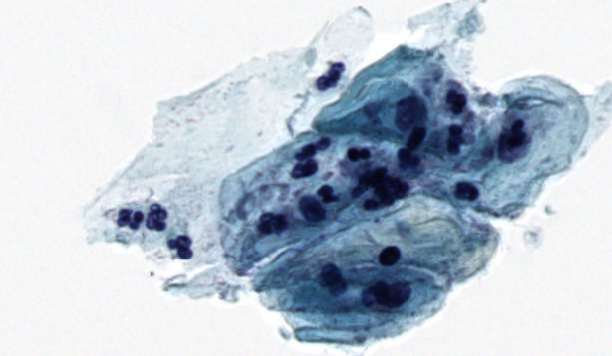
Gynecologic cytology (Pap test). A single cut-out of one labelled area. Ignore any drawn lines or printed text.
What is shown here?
Seen here: intermediate squamous cell(s) (category: normal cellular component).